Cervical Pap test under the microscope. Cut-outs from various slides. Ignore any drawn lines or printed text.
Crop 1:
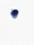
This shows polymorphonuclear neutrophil(s).
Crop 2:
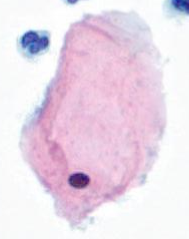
Read as superficial squamous cell(s).
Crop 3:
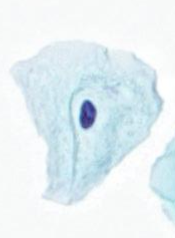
Superficial squamous cell(s).
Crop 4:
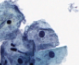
Seen here: shift in flora suggestive of bacterial vaginosis (category: organism).
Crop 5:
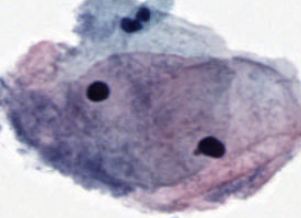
Seen here: superficial squamous cell(s) (category: normal cellular component).
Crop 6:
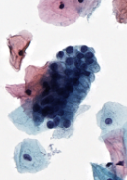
The finding here is endocervical glandular cell(s).